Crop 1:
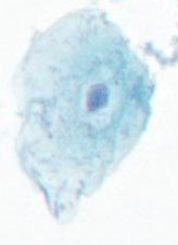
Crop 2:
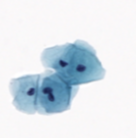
Pap test, light microscopy.
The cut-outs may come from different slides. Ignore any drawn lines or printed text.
Crop 1: superficial squamous cell(s)
Crop 2: intermediate squamous cell(s)